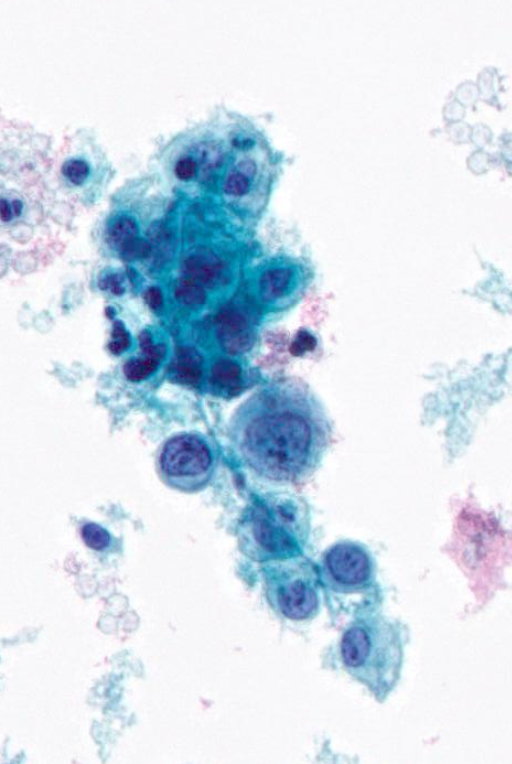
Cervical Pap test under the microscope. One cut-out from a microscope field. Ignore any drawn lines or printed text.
The finding here is adenocarcinoma, NOS.